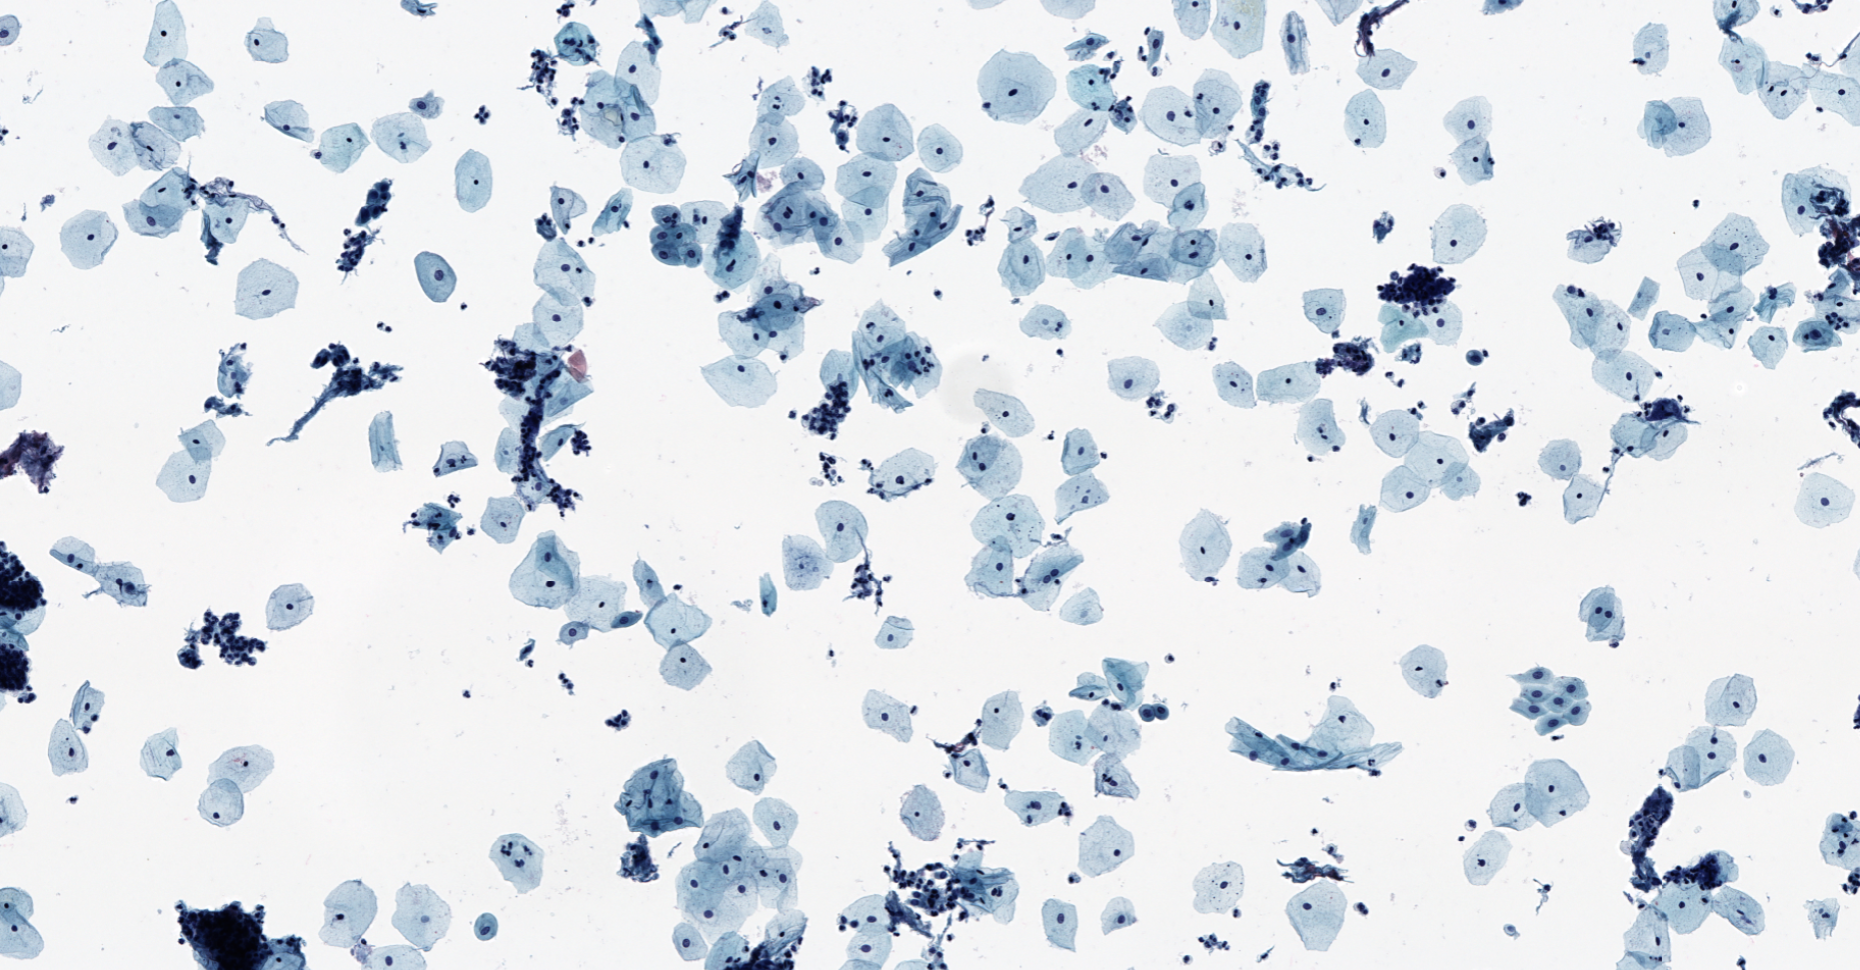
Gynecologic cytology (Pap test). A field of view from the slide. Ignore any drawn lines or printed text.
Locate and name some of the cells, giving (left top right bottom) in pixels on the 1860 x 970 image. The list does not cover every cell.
Polymorphonuclear neutrophil(s) at (170 599 283 706)
Polymorphonuclear neutrophil(s) at (1140 394 1195 450)
Parabasal cell(s) at (1455 334 1503 378)